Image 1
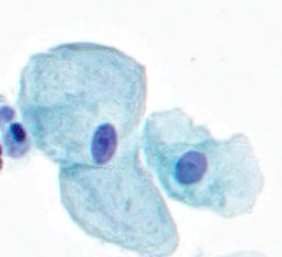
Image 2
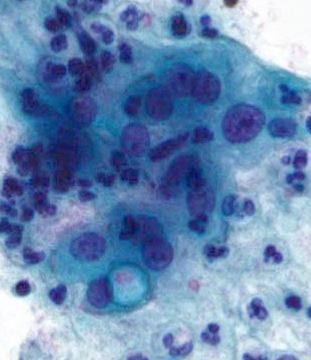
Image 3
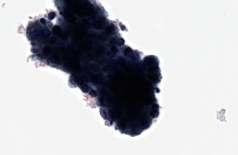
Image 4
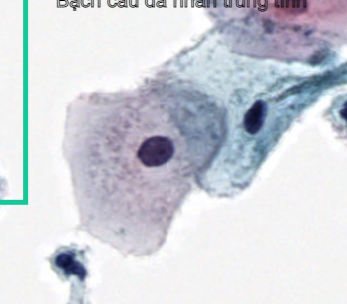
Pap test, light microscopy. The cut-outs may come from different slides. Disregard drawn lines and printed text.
Image 1: atypical squamous cells of undetermined significance (ASC-US)
Image 2: ASC-H
Image 3: high-grade squamous intraepithelial lesion (HSIL)
Image 4: intermediate squamous cell(s)